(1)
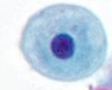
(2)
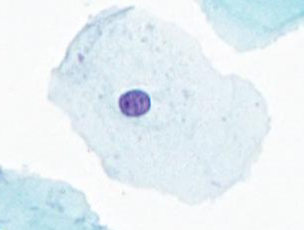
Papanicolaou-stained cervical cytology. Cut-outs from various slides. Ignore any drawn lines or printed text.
{"image_1": "parabasal cell(s)", "image_2": "intermediate squamous cell(s)"}